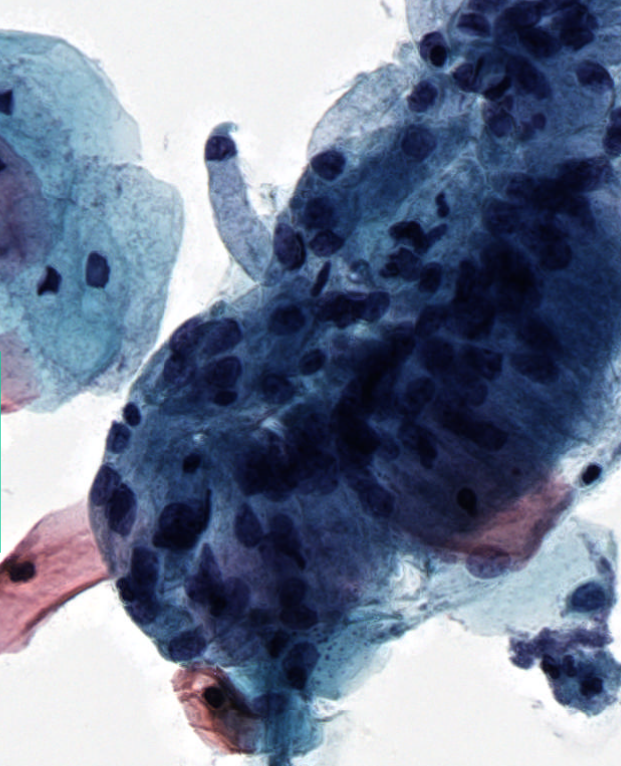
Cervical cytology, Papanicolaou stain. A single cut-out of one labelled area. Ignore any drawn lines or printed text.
Interpretation: endocervical cell(s).